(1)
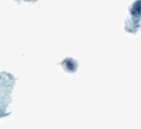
Gynecologic cytology (Pap test).
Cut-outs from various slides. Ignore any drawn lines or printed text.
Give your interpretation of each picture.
Seen here: Trichomonas vaginalis (category: organism).
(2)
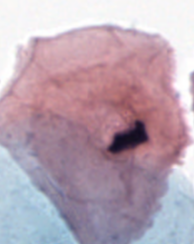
Interpretation: superficial squamous cell(s).
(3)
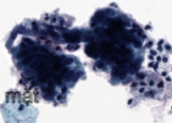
Interpretation: endocervical glandular cell(s).
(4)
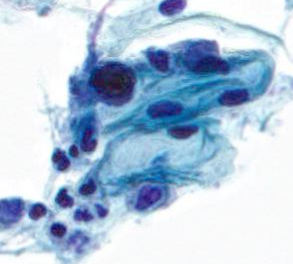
Atypical squamous cells, cannot exclude HSIL (ASC-H).
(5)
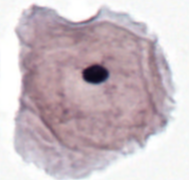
This shows superficial squamous cell(s).
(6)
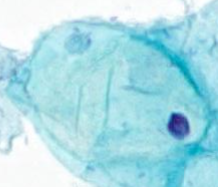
Superficial squamous cell(s).